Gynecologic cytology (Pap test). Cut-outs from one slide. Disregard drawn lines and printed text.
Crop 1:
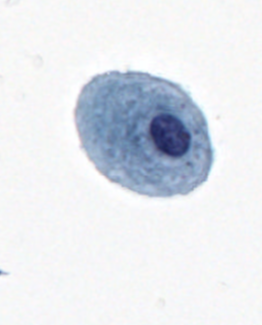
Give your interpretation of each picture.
This shows squamous metaplasia.
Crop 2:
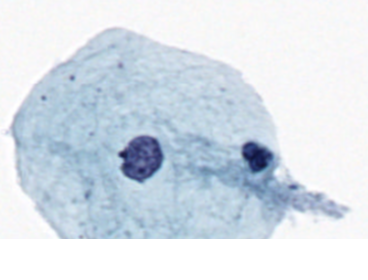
This shows intermediate squamous cell(s).
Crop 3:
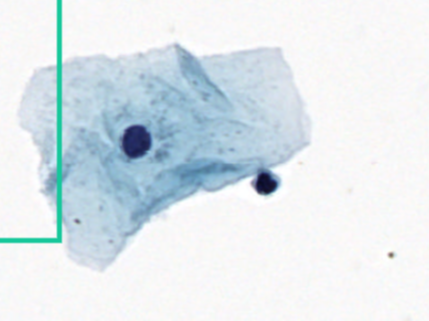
Seen here: superficial squamous cell(s) (category: normal cellular component).
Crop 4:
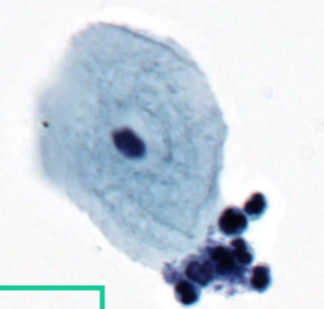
Superficial squamous cell(s).
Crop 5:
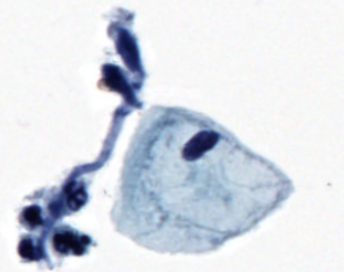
Read as intermediate squamous cell(s).